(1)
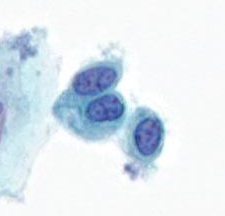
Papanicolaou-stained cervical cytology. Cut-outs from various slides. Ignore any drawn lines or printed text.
The finding here is parabasal cell(s).
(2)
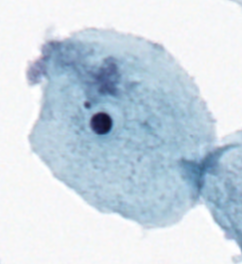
The finding here is superficial squamous cell(s).
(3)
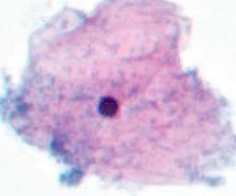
Gardnerella vaginalis. Category: organism.
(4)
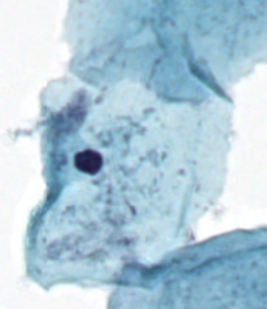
Superficial squamous cell(s).
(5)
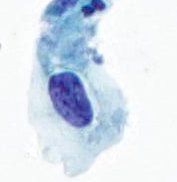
HSIL.